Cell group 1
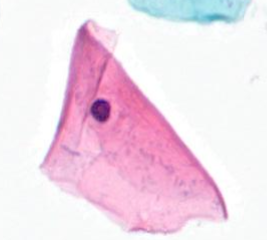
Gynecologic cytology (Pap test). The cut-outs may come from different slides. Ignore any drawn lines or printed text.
Superficial squamous cell(s).
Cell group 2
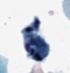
Endocervical cell(s).
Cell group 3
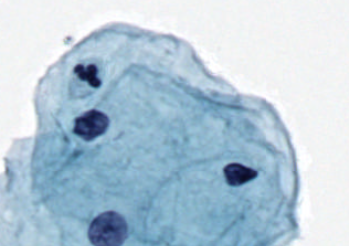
Seen here: intermediate squamous cell(s) (category: normal cellular component).
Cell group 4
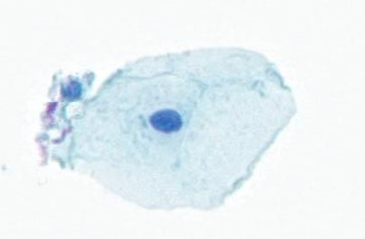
Intermediate squamous cell(s). Category: normal cellular component.